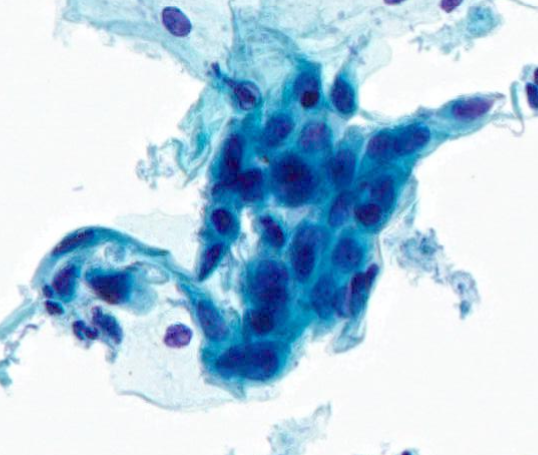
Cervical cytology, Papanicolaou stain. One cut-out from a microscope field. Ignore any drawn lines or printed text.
Finding: squamous metaplasia
Category: non-neoplastic finding